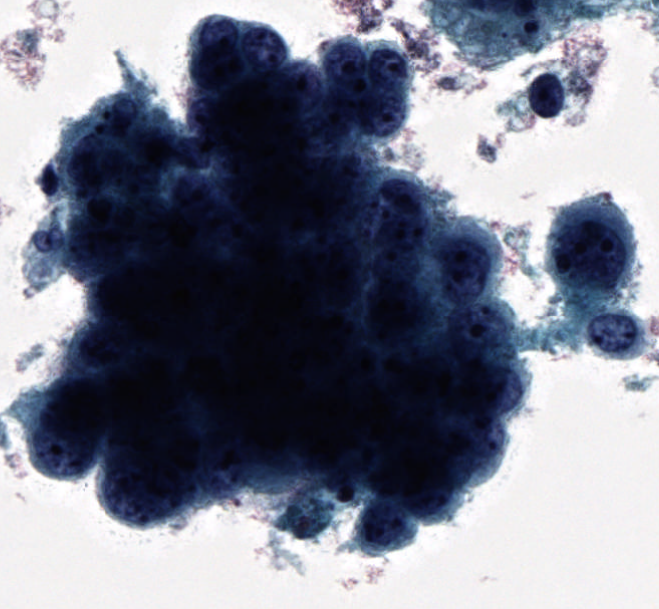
Papanicolaou-stained cervical cytology.
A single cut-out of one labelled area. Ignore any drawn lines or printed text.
Finding: adenocarcinoma, NOS
Category: epithelial cell abnormality, glandular